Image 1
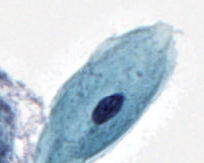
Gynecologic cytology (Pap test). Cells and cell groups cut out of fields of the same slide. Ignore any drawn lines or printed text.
Seen here: intermediate squamous cell(s) (category: normal cellular component).
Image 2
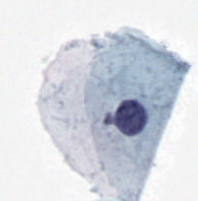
The finding here is intermediate squamous cell(s).
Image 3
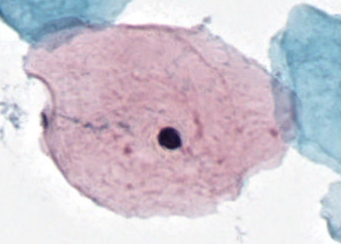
Superficial squamous cell(s).
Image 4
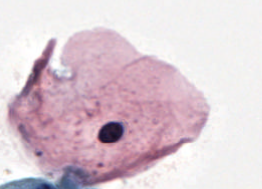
Superficial squamous cell(s). Category: normal cellular component.
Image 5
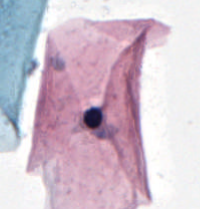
This shows superficial squamous cell(s).
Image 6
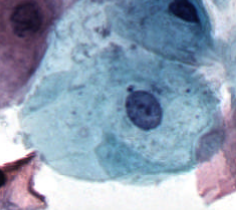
This shows intermediate squamous cell(s).
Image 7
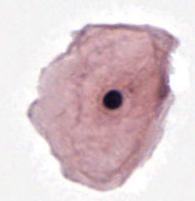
The finding here is superficial squamous cell(s).
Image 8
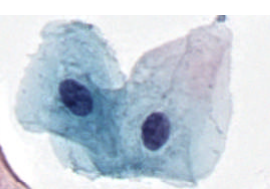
Interpretation: intermediate squamous cell(s).